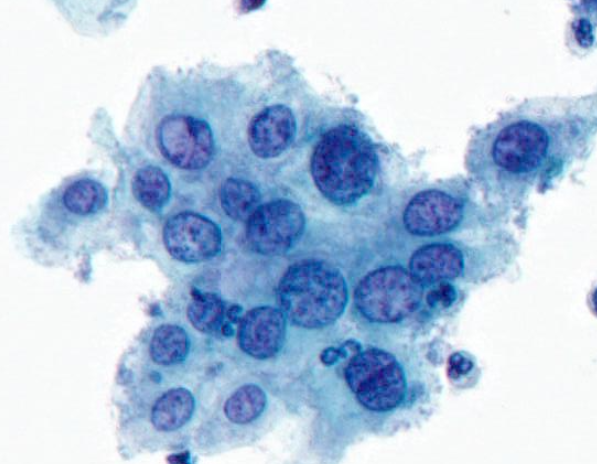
Pap test, light microscopy.
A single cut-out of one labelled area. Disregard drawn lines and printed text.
Finding: HSIL
Category: epithelial cell abnormality, squamous